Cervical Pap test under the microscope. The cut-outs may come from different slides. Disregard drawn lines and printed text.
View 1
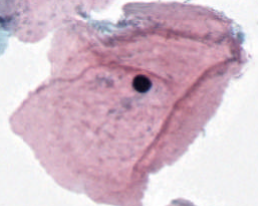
Superficial squamous cell(s).
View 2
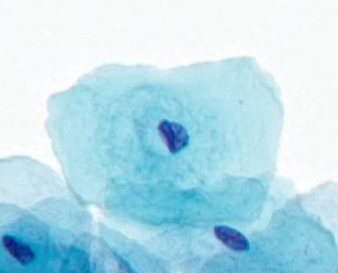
The finding here is intermediate squamous cell(s).
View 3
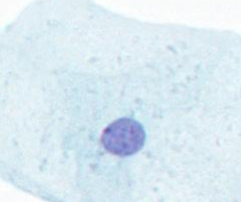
The finding here is intermediate squamous cell(s).
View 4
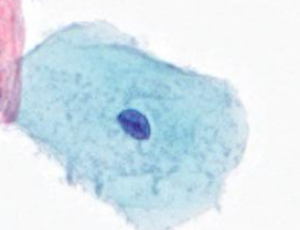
Seen here: intermediate squamous cell(s) (category: normal cellular component).
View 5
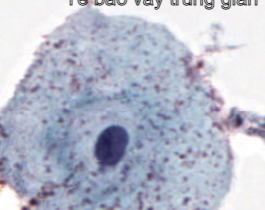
The finding here is intermediate squamous cell(s).
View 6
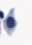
Keratotic change.
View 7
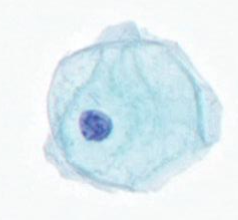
This shows intermediate squamous cell(s).
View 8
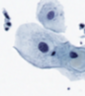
Intermediate squamous cell(s).